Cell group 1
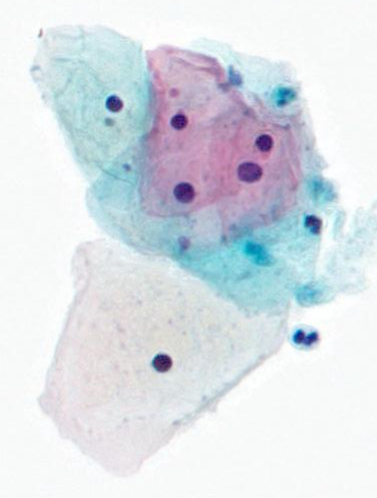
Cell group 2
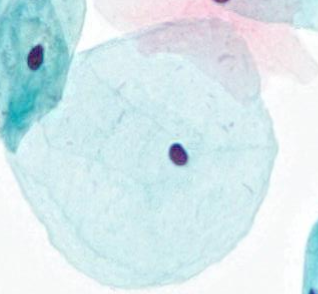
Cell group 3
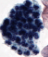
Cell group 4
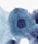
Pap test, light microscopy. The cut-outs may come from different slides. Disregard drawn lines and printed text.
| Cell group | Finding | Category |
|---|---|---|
| 1 | superficial squamous cell(s) | normal cellular component |
| 2 | superficial squamous cell(s) | normal cellular component |
| 3 | polymorphonuclear neutrophil(s) | - |
| 4 | intermediate squamous cell(s) | normal cellular component |